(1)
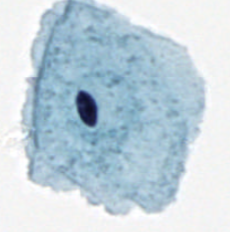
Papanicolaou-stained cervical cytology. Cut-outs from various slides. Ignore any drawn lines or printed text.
Finding: intermediate squamous cell(s)
Category: normal cellular component
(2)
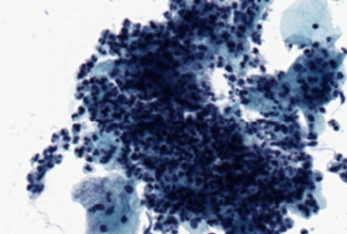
Finding: neutrophil(s)
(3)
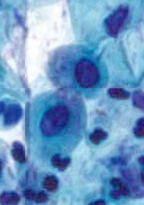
Finding: squamous metaplasia
Category: non-neoplastic finding
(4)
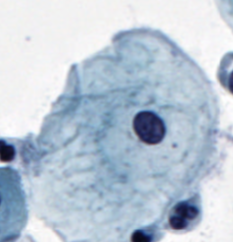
Finding: intermediate squamous cell(s)
Category: normal cellular component